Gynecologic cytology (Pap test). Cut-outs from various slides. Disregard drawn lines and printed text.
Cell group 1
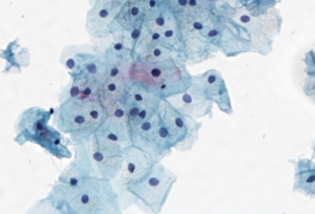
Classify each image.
Intermediate squamous cell(s).
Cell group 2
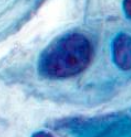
Seen here: ASC-US (category: epithelial cell abnormality, squamous).
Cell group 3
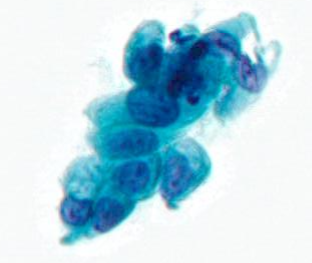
Endocervical cell(s).
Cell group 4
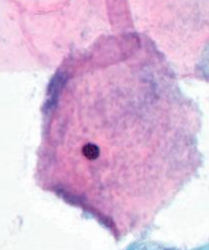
The finding here is superficial squamous cell(s).
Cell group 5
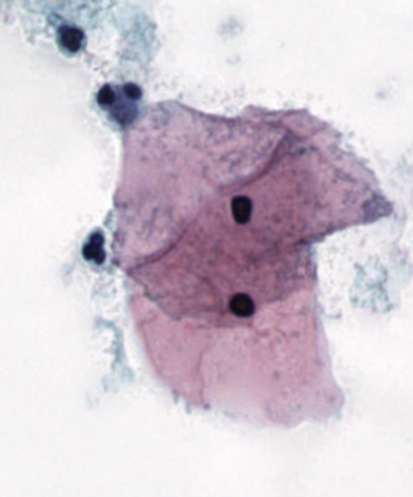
Seen here: superficial squamous cell(s) (category: normal cellular component).